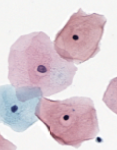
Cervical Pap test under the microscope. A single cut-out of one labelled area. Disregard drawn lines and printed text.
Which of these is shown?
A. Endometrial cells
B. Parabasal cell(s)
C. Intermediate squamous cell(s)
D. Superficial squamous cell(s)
D. Superficial squamous cell(s)